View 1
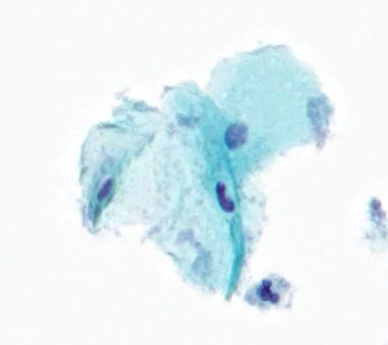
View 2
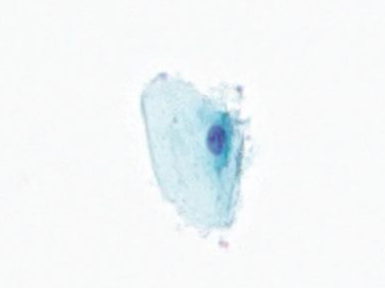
Gynecologic cytology (Pap test).
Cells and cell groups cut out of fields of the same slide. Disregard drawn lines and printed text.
View 1: intermediate squamous cell(s)
View 2: intermediate squamous cell(s)